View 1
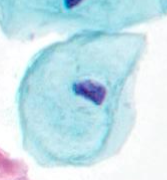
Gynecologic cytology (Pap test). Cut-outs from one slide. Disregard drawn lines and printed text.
Finding: intermediate squamous cell(s)
Category: normal cellular component
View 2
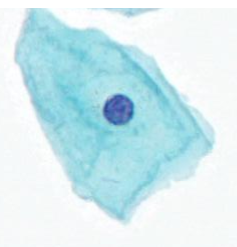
Finding: intermediate squamous cell(s)
Category: normal cellular component
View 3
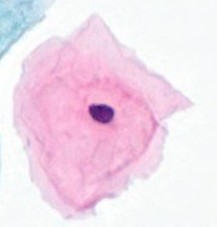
Finding: superficial squamous cell(s)
Category: normal cellular component
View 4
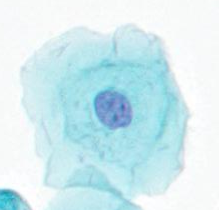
Finding: intermediate squamous cell(s)
Category: normal cellular component
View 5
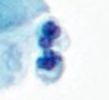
Finding: polymorphonuclear neutrophil(s)